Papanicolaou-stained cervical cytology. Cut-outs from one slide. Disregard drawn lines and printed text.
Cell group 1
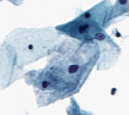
The finding here is Gardnerella vaginalis (shift in flora suggestive of bacterial vaginosis).
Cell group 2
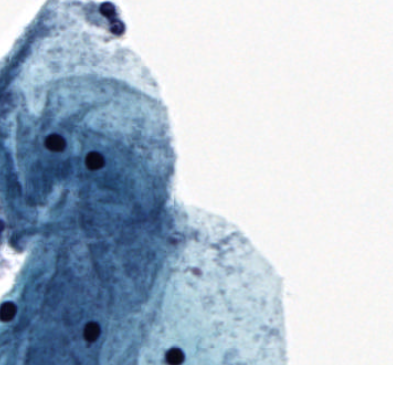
Seen here: superficial squamous cell(s) (category: normal cellular component).